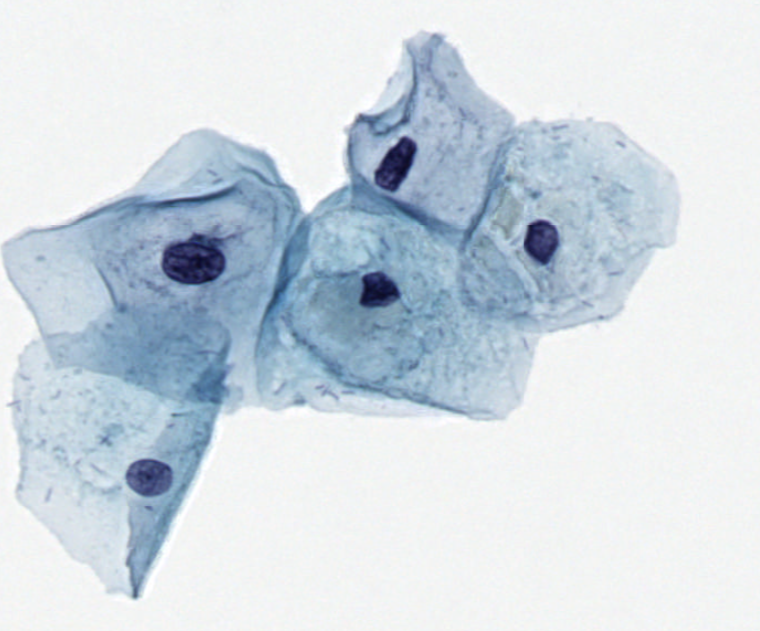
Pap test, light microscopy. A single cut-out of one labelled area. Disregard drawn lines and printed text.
Intermediate squamous cell(s). Category: normal cellular component.